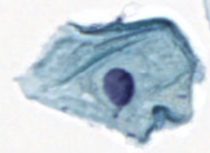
Gynecologic cytology (Pap test).
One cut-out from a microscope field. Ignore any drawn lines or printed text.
Finding: intermediate squamous cell(s)
Category: normal cellular component